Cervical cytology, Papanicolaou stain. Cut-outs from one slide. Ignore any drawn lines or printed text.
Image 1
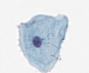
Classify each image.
Interpretation: intermediate squamous cell(s).
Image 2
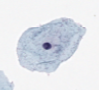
This shows intermediate squamous cell(s).
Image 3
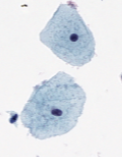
The finding here is intermediate squamous cell(s).
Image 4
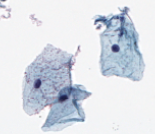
The finding here is intermediate squamous cell(s).
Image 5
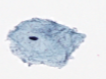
Interpretation: intermediate squamous cell(s).
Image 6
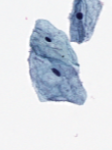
Intermediate squamous cell(s).